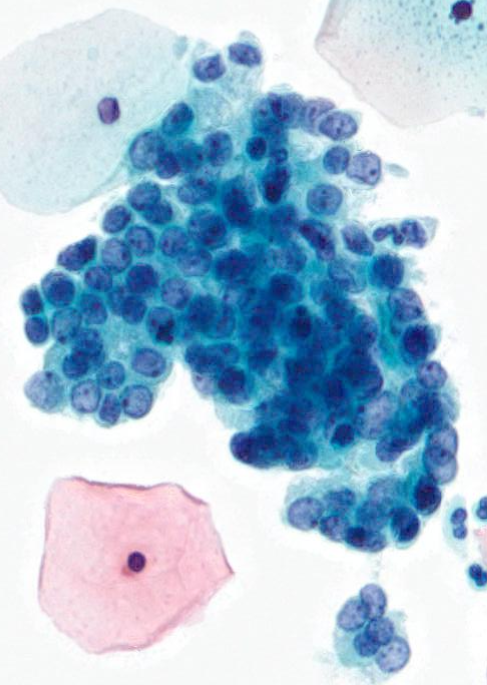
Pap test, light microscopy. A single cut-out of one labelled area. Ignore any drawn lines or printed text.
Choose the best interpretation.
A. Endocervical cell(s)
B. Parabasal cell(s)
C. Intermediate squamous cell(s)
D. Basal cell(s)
A. Endocervical cell(s)